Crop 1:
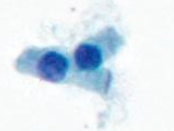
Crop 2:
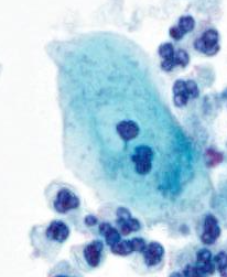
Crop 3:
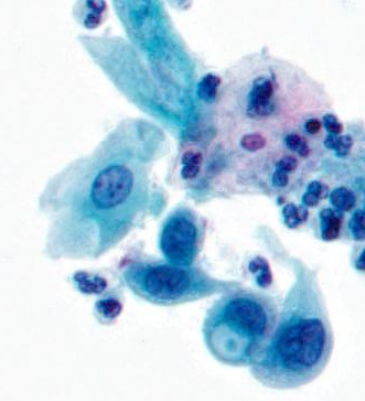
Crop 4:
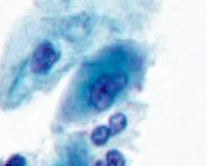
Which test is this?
Papanicolaou-stained cervical cytology.
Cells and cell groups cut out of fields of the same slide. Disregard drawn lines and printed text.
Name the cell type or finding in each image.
Crop 1: endocervical glandular cell(s)
Crop 2: superficial squamous cell(s)
Crop 3: squamous metaplasia
Crop 4: squamous metaplasia